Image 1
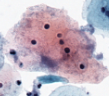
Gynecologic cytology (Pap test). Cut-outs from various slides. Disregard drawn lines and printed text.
Seen here: superficial squamous cell(s) (category: normal cellular component).
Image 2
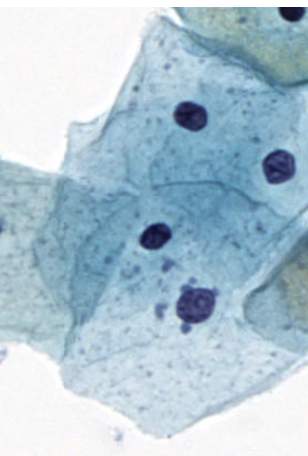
Interpretation: intermediate squamous cell(s).
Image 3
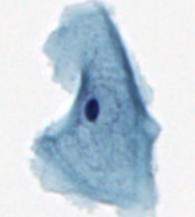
This shows intermediate squamous cell(s).
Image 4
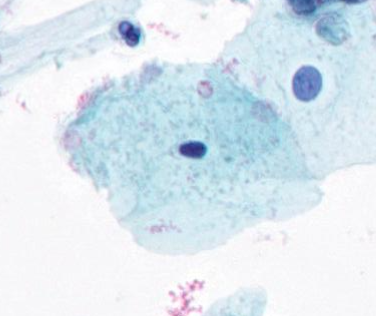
Interpretation: superficial squamous cell(s).
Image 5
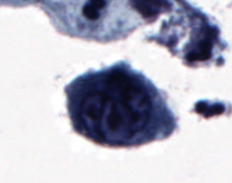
This shows HSV-infected cell(s).